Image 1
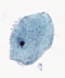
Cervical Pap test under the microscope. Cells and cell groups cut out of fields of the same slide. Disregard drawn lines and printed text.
{"finding": "intermediate squamous cell(s)", "category": "normal cellular component"}
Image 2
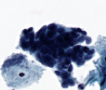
{"finding": "endometrial cells"}